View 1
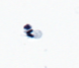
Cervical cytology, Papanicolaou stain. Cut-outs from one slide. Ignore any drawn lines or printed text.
Interpretation: polymorphonuclear neutrophil(s).
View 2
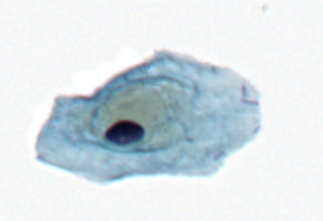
Superficial squamous cell(s). Category: normal cellular component.
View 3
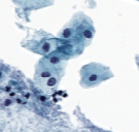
The finding here is intermediate squamous cell(s).
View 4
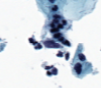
Read as polymorphonuclear neutrophil(s).
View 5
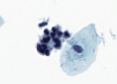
Read as polymorphonuclear neutrophil(s).
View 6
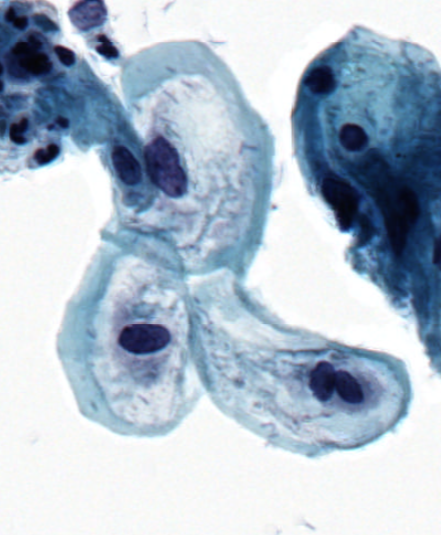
Read as LSIL.